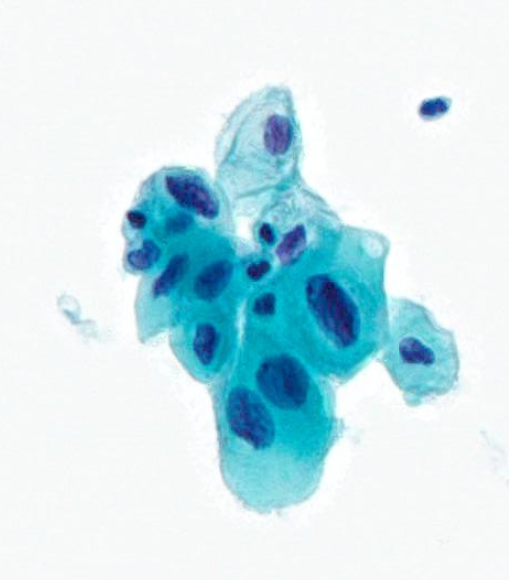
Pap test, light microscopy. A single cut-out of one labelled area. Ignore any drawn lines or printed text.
Read as low-grade squamous intraepithelial lesion (LSIL).